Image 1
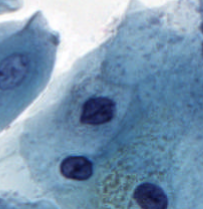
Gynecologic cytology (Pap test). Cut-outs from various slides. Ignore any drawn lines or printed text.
Seen here: intermediate squamous cell(s) (category: normal cellular component).
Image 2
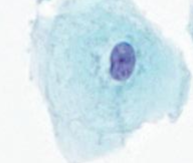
Intermediate squamous cell(s).
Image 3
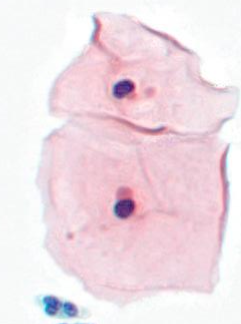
Superficial squamous cell(s). Category: normal cellular component.
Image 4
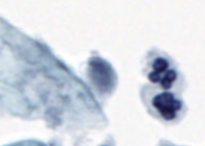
Interpretation: Trichomonas vaginalis.
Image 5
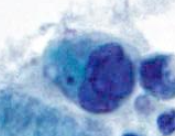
This shows cellular changes consistent with herpes simplex virus.